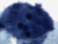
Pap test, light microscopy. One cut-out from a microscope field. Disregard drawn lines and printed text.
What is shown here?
Gardnerella vaginalis. Category: organism.